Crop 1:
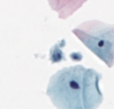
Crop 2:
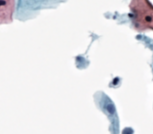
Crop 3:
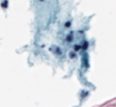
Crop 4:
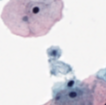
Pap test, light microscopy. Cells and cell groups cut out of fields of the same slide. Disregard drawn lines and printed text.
Crop 1: Trichomonas vaginalis
Crop 2: Trichomonas vaginalis
Crop 3: Trichomonas vaginalis
Crop 4: Trichomonas vaginalis